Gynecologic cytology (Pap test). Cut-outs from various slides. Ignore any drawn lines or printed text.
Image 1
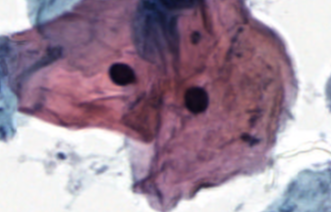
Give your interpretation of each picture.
Superficial squamous cell(s).
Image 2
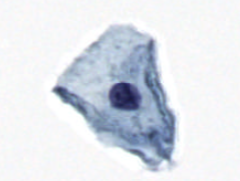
Intermediate squamous cell(s). Category: normal cellular component.
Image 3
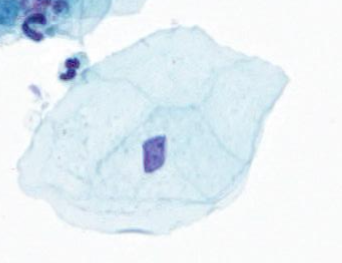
Intermediate squamous cell(s).
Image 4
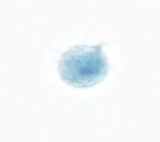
Seen here: Trichomonas vaginalis (category: organism).
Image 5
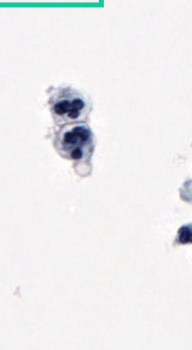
Read as neutrophil(s).